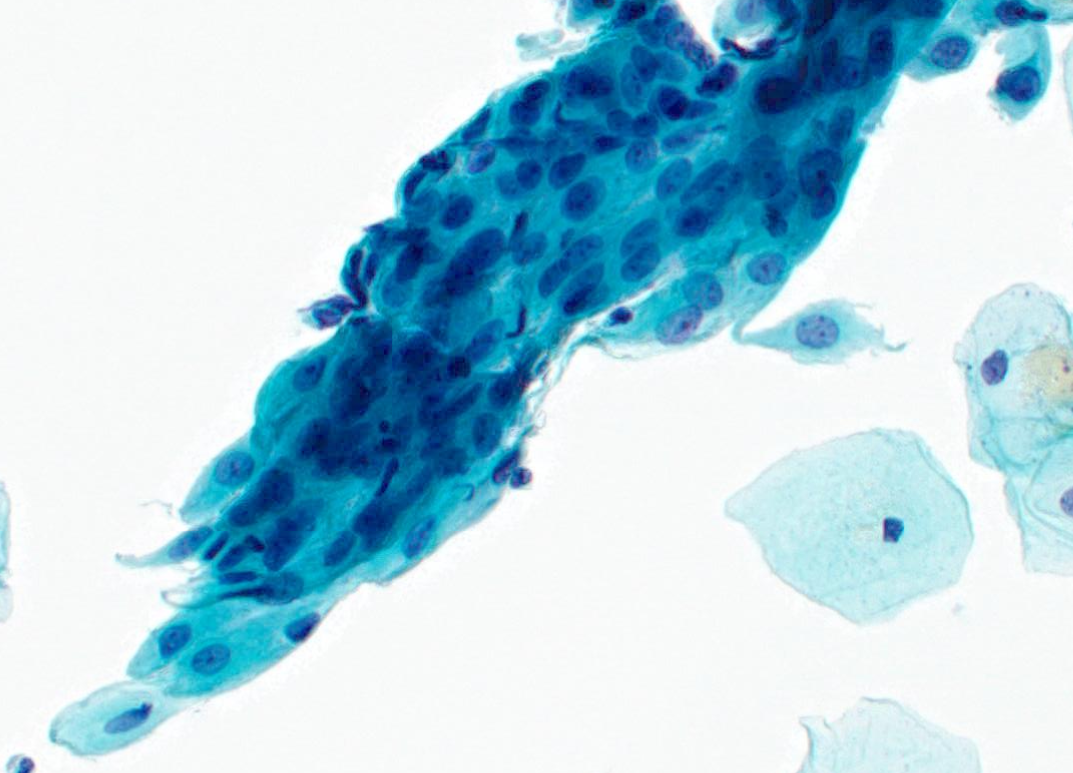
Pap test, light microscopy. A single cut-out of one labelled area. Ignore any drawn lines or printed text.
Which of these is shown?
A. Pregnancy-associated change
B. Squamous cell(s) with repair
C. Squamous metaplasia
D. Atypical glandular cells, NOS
C. Squamous metaplasia